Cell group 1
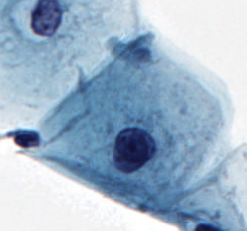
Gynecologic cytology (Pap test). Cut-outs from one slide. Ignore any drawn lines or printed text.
Intermediate squamous cell(s). Category: normal cellular component.
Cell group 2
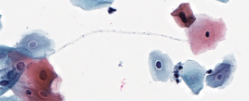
This shows Candida spp.
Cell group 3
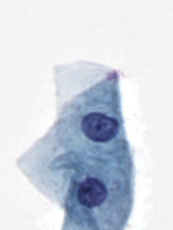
The finding here is intermediate squamous cell(s).
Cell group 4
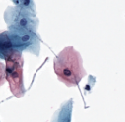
Interpretation: Candida spp.
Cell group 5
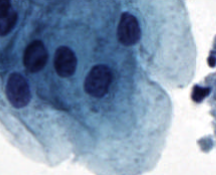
This shows intermediate squamous cell(s).
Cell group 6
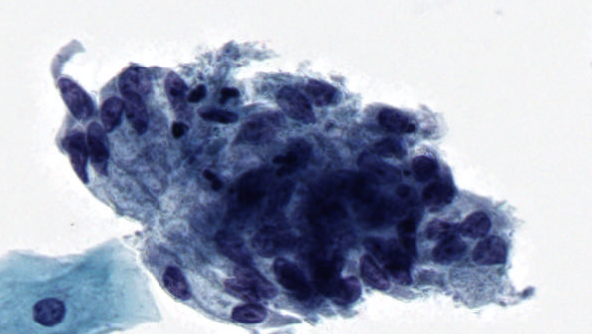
Seen here: endocervical glandular cell(s) (category: normal cellular component).
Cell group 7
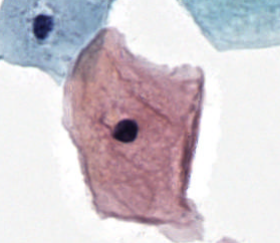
Interpretation: superficial squamous cell(s).
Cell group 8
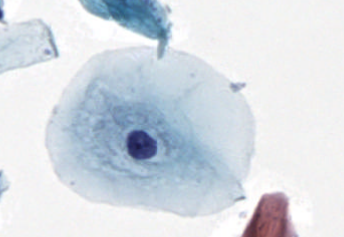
This shows intermediate squamous cell(s).